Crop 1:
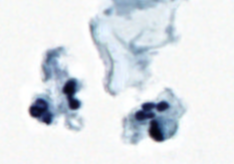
Papanicolaou-stained cervical cytology.
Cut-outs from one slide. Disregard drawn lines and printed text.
Neutrophil(s).
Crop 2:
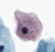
The finding here is superficial squamous cell(s).
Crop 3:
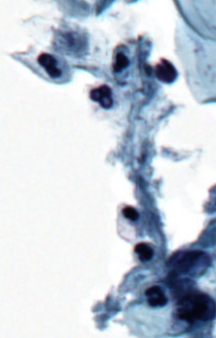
The finding here is neutrophil(s).
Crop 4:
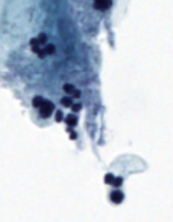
This shows neutrophil(s).
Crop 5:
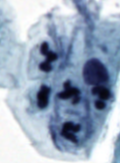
Read as neutrophil(s).